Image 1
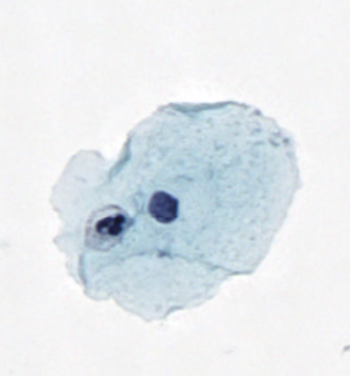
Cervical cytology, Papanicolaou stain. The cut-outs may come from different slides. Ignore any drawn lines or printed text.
Finding: intermediate squamous cell(s)
Category: normal cellular component
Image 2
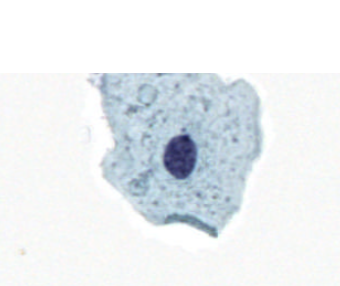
Finding: intermediate squamous cell(s)
Category: normal cellular component